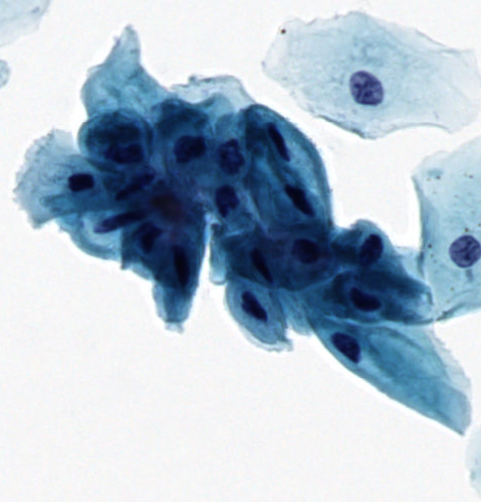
Pap test, light microscopy.
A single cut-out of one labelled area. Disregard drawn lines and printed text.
This shows parabasal cell(s).